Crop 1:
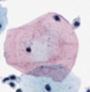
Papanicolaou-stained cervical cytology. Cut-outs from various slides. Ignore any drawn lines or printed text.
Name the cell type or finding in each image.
This shows superficial squamous cell(s).
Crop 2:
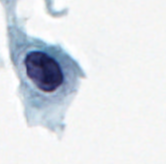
This shows atypical squamous cells, cannot exclude HSIL (ASC-H).
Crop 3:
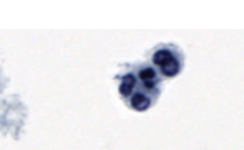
The finding here is polymorphonuclear neutrophil(s).
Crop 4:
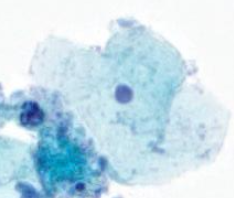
Gardnerella vaginalis.